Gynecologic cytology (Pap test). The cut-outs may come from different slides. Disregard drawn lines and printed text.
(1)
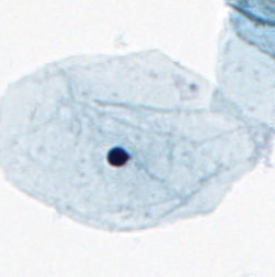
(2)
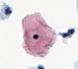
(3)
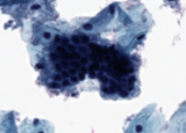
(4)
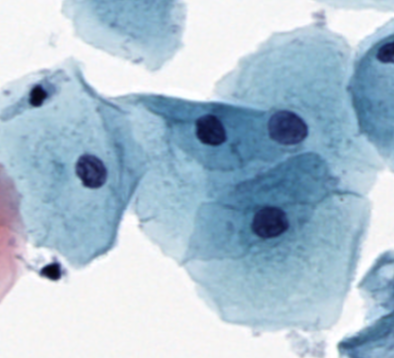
Image 1: superficial squamous cell(s)
Image 2: superficial squamous cell(s)
Image 3: endocervical glandular cell(s)
Image 4: intermediate squamous cell(s)